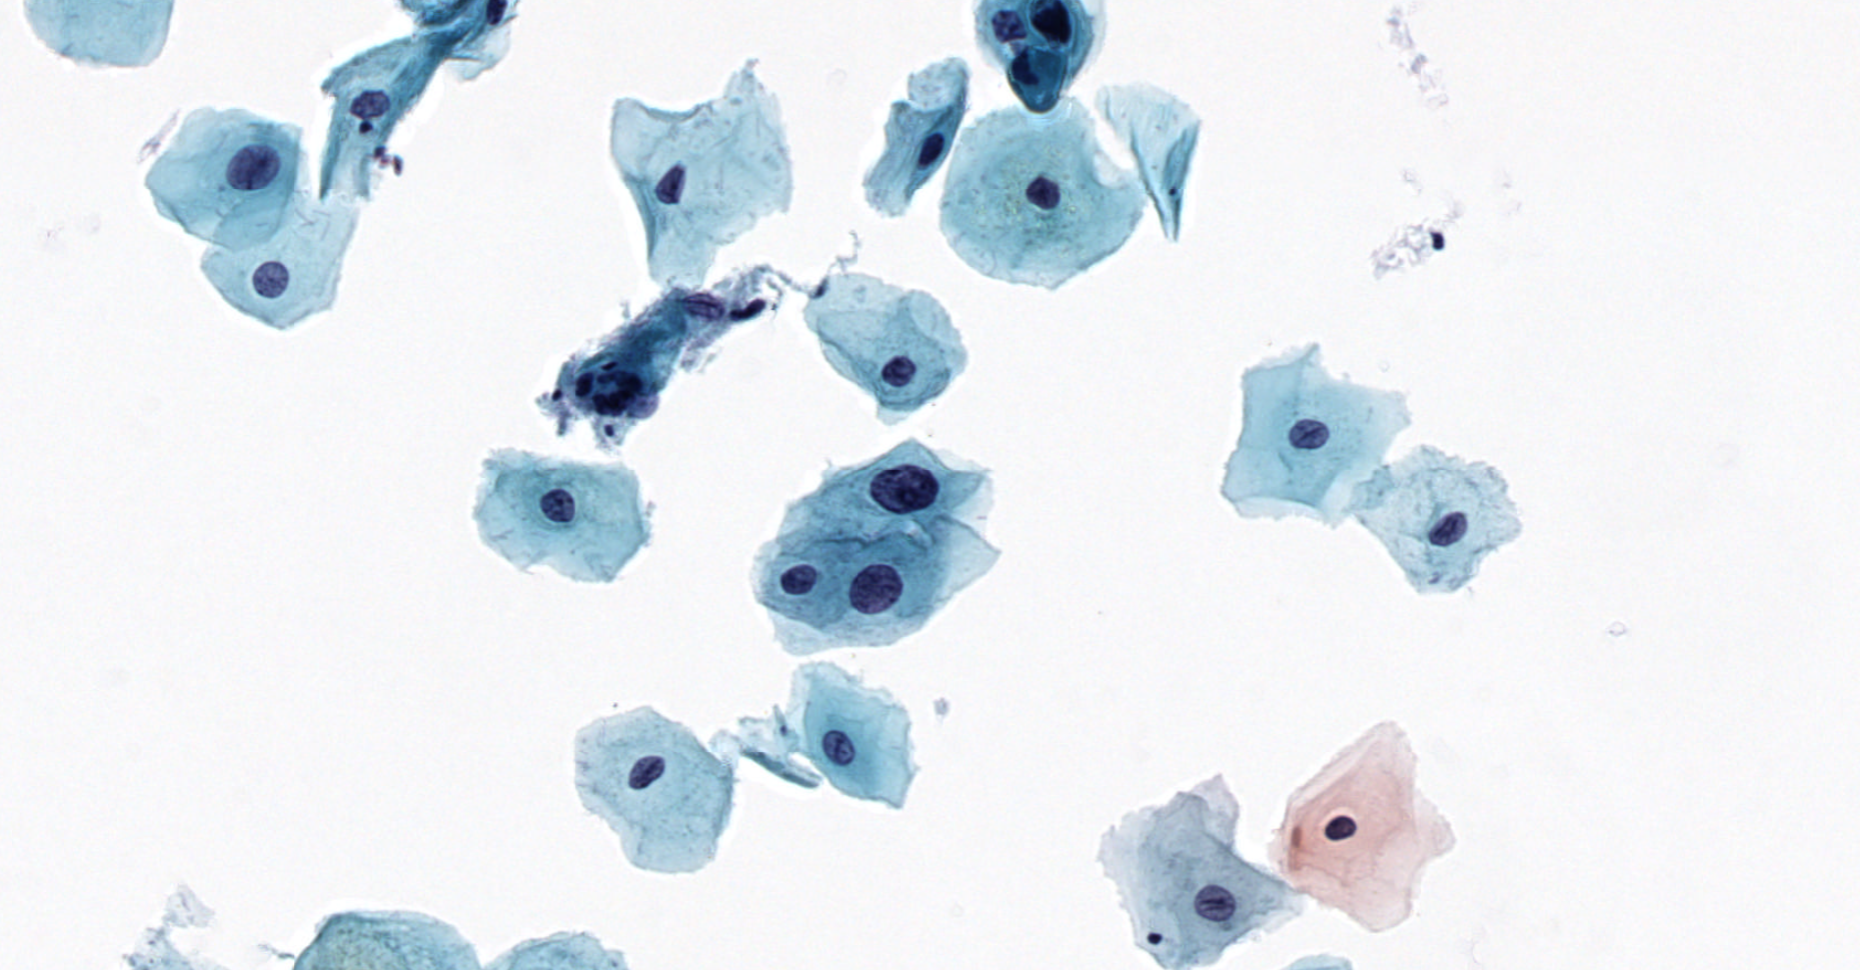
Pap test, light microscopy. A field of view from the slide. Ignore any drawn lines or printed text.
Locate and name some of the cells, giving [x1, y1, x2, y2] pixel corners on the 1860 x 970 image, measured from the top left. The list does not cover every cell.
Intermediate squamous cell(s) at [87, 69, 402, 340]
Atypical squamous cells of undetermined significance (ASC-US) at [711, 416, 1044, 652]
ASC-H at [932, 0, 1147, 120]
Intermediate squamous cell(s) at [1200, 316, 1423, 560]